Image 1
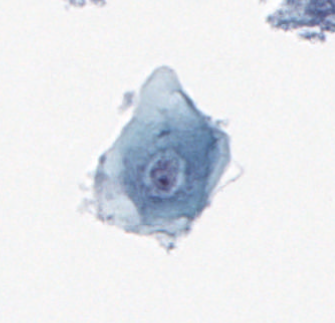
Papanicolaou-stained cervical cytology.
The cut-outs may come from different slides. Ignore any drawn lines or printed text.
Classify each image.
The finding here is squamous cell(s) with a perinuclear halo.
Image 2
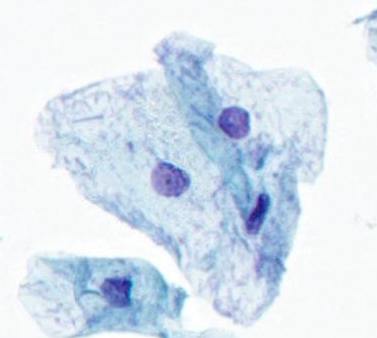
The finding here is LSIL.
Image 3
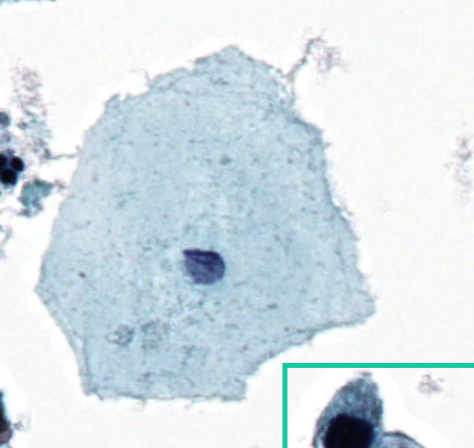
Seen here: intermediate squamous cell(s) (category: normal cellular component).
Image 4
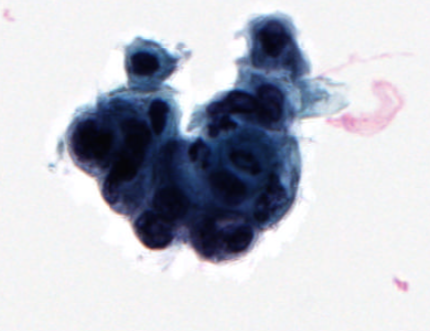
Interpretation: high-grade squamous intraepithelial lesion (HSIL).
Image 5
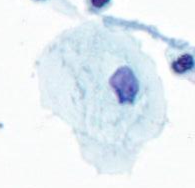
Intermediate squamous cell(s). Category: normal cellular component.